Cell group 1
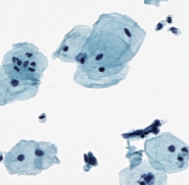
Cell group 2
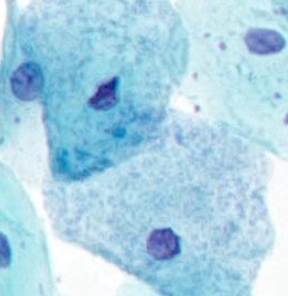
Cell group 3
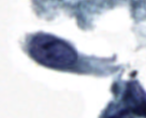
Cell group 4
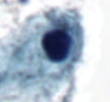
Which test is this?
Gynecologic cytology (Pap test).
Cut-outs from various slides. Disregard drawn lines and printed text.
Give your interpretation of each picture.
Cell group 1: intermediate squamous cell(s)
Cell group 2: shift in flora suggestive of bacterial vaginosis
Cell group 3: endocervical cell(s)
Cell group 4: superficial squamous cell(s)